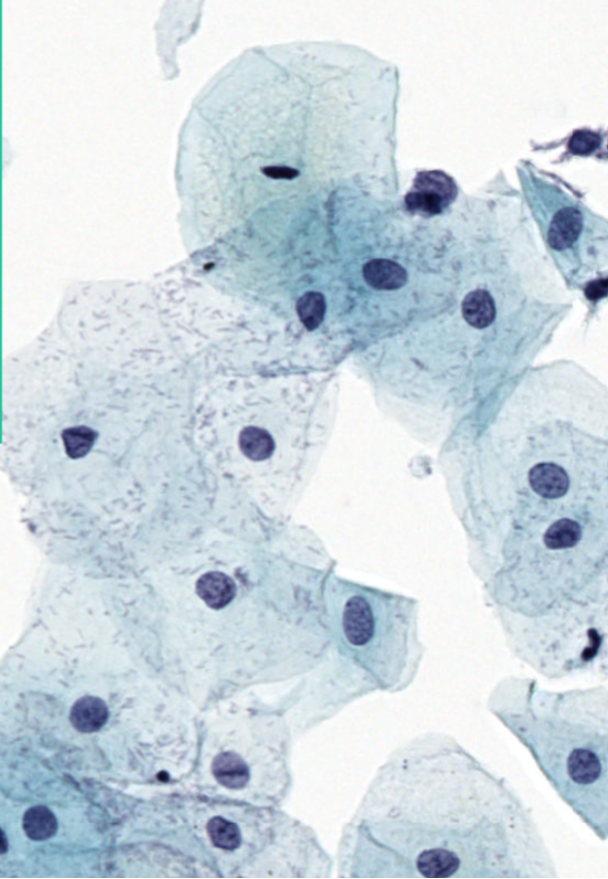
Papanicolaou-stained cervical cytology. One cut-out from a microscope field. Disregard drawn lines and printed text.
This shows intermediate squamous cell(s).